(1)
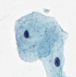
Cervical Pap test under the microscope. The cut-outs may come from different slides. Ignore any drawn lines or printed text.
Read as intermediate squamous cell(s).
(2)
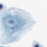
The finding here is squamous cell(s) with a perinuclear halo.
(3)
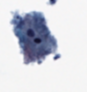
Read as Gardnerella vaginalis (shift in flora suggestive of bacterial vaginosis).
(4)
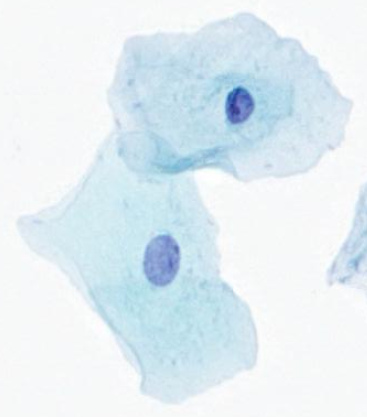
This shows intermediate squamous cell(s).